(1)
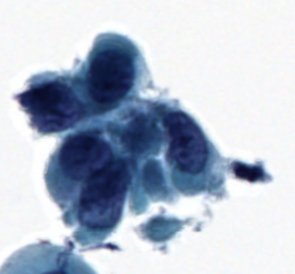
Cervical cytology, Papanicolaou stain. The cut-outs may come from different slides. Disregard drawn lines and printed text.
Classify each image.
The finding here is HSIL.
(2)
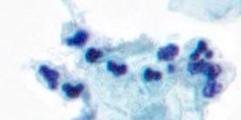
The finding here is neutrophil(s).
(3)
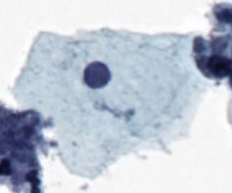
This shows intermediate squamous cell(s).
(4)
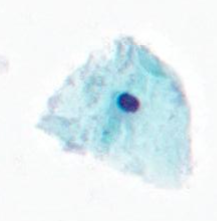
Superficial squamous cell(s). Category: normal cellular component.
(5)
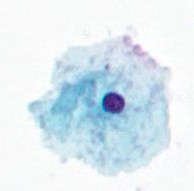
Read as superficial squamous cell(s).
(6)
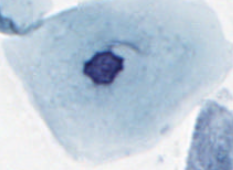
Read as superficial squamous cell(s).